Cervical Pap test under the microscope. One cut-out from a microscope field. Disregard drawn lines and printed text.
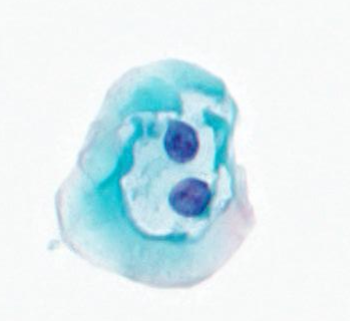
Finding: low-grade squamous intraepithelial lesion (LSIL)
Category: epithelial cell abnormality, squamous